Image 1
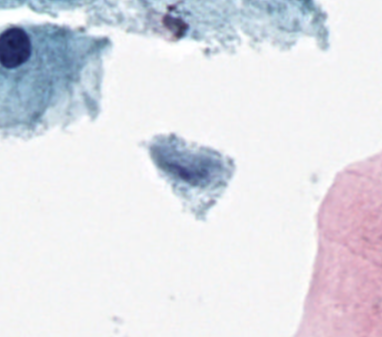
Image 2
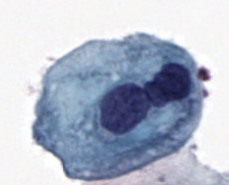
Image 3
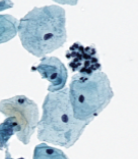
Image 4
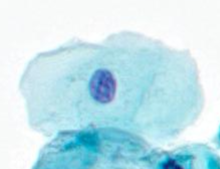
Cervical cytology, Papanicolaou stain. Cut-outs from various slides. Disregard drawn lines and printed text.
Image 1: Trichomonas vaginalis
Image 2: atypical squamous cells of undetermined significance (ASC-US)
Image 3: intermediate squamous cell(s)
Image 4: intermediate squamous cell(s)